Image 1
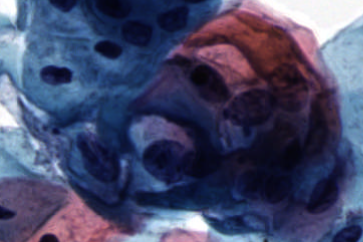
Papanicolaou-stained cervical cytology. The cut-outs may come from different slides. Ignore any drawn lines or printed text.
{"finding": "LSIL", "category": "epithelial cell abnormality, squamous"}
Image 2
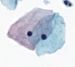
{"finding": "superficial squamous cell(s)", "category": "normal cellular component"}
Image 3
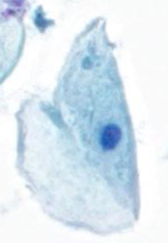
{"finding": "superficial squamous cell(s)", "category": "normal cellular component"}
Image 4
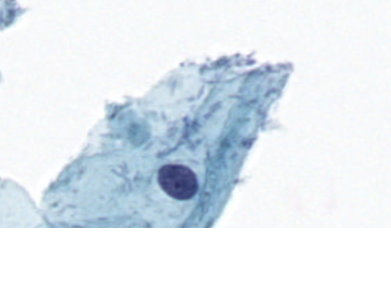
{"finding": "intermediate squamous cell(s)", "category": "normal cellular component"}